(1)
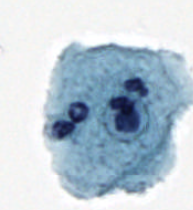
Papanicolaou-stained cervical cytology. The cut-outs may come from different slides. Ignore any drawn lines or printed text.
Intermediate squamous cell(s). Category: normal cellular component.
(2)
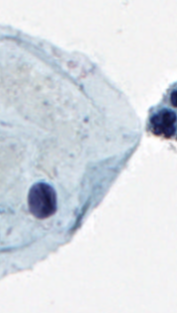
Intermediate squamous cell(s).